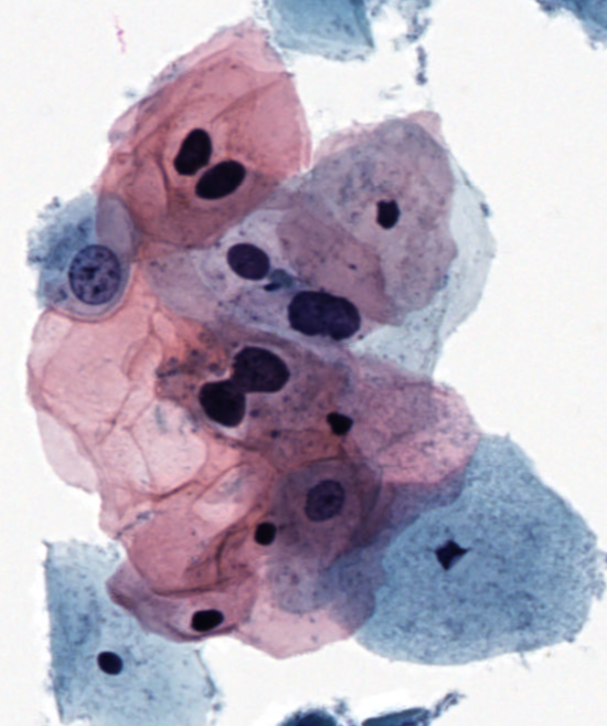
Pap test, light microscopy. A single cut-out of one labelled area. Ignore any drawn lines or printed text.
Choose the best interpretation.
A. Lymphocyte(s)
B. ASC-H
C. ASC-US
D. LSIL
D. LSIL